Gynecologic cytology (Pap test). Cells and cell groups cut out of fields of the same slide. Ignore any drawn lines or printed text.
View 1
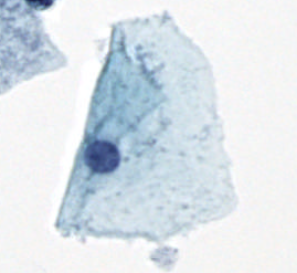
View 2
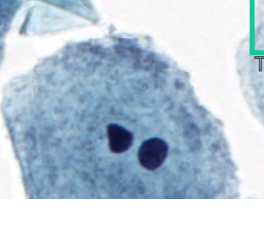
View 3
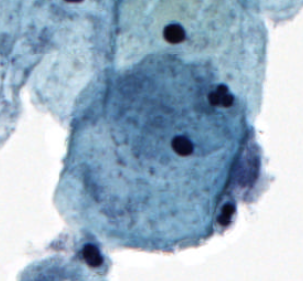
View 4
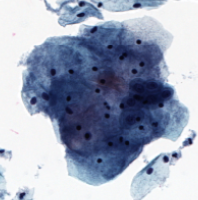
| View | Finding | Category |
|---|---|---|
| 1 | intermediate squamous cell(s) | normal cellular component |
| 2 | shift in flora suggestive of bacterial vaginosis | organism |
| 3 | superficial squamous cell(s) | normal cellular component |
| 4 | shift in flora suggestive of bacterial vaginosis | organism |